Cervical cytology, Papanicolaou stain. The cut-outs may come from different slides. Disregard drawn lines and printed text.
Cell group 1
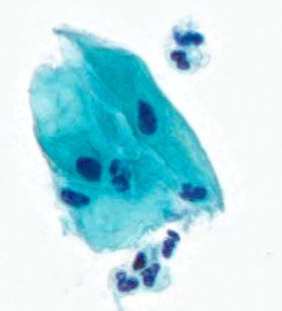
Interpretation: intermediate squamous cell(s).
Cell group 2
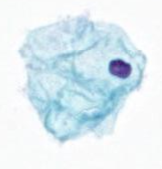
Read as intermediate squamous cell(s).
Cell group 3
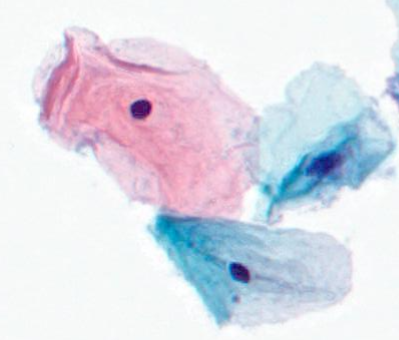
This shows superficial squamous cell(s).
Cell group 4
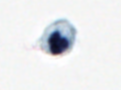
Neutrophil(s).